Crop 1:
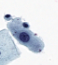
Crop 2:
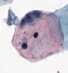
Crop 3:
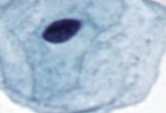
Papanicolaou-stained cervical cytology.
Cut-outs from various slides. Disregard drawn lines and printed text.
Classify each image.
Crop 1: intermediate squamous cell(s)
Crop 2: superficial squamous cell(s)
Crop 3: superficial squamous cell(s)